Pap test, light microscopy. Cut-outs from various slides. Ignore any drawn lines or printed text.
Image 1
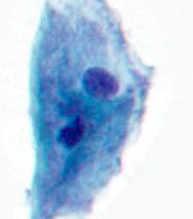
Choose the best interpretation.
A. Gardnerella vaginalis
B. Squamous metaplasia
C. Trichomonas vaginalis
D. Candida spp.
A. Gardnerella vaginalis
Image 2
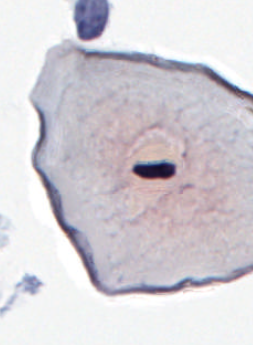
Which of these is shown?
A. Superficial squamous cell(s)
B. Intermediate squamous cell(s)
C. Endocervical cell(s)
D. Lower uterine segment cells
A. Superficial squamous cell(s)
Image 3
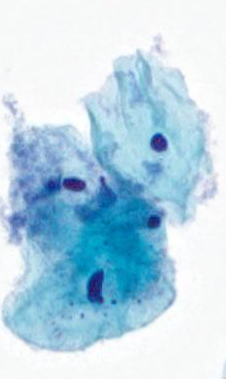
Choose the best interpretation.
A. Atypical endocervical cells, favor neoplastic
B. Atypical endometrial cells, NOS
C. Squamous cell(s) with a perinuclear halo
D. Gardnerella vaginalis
D. Gardnerella vaginalis